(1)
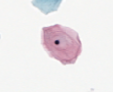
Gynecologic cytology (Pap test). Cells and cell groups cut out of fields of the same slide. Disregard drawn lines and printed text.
The finding here is superficial squamous cell(s).
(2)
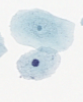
Seen here: superficial squamous cell(s) (category: normal cellular component).
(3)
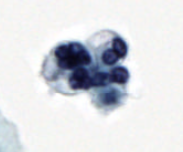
Read as neutrophil(s).
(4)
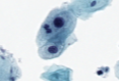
Seen here: intermediate squamous cell(s) (category: normal cellular component).
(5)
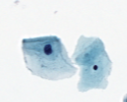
Intermediate squamous cell(s).
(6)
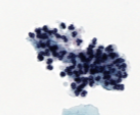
Interpretation: neutrophil(s).